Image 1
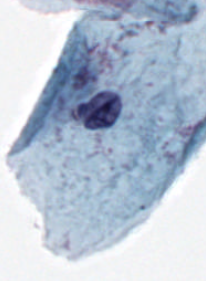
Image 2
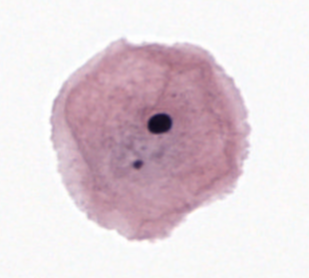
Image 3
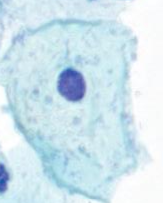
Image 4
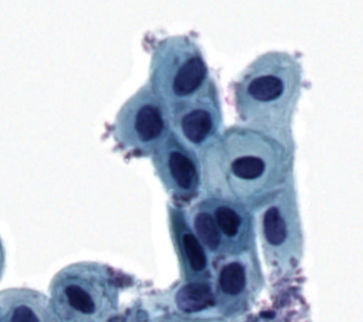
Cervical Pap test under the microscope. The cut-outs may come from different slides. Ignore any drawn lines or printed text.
{"image_1": "intermediate squamous cell(s)", "image_2": "superficial squamous cell(s)", "image_3": "intermediate squamous cell(s)", "image_4": "ASC-H"}